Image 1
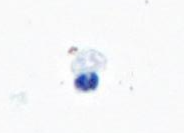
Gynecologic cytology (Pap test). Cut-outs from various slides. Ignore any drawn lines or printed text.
Neutrophil(s).
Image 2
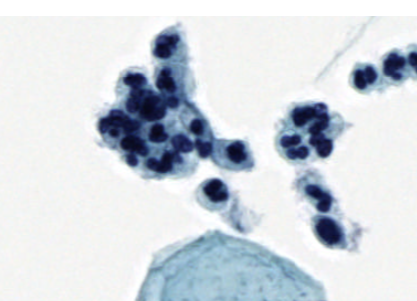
This shows neutrophil(s).